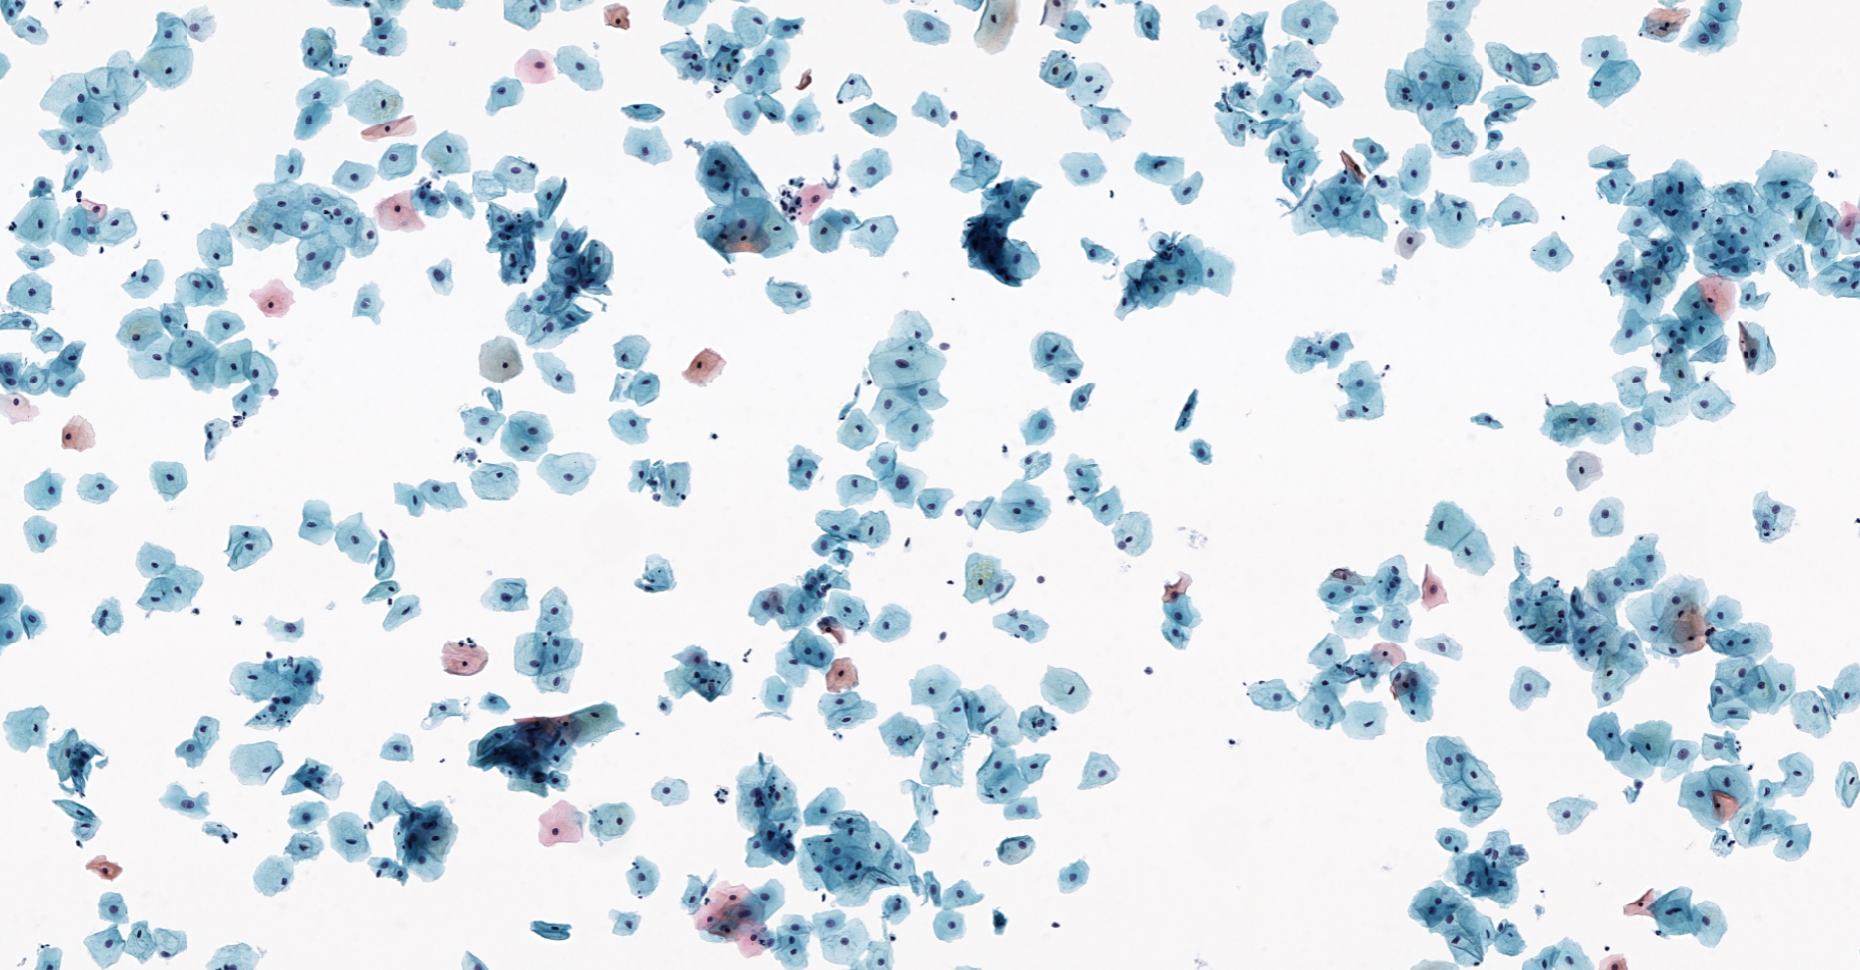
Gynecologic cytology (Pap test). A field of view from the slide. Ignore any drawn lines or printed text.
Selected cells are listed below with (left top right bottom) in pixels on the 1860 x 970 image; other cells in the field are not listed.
- (859 436 953 515): ASC-US